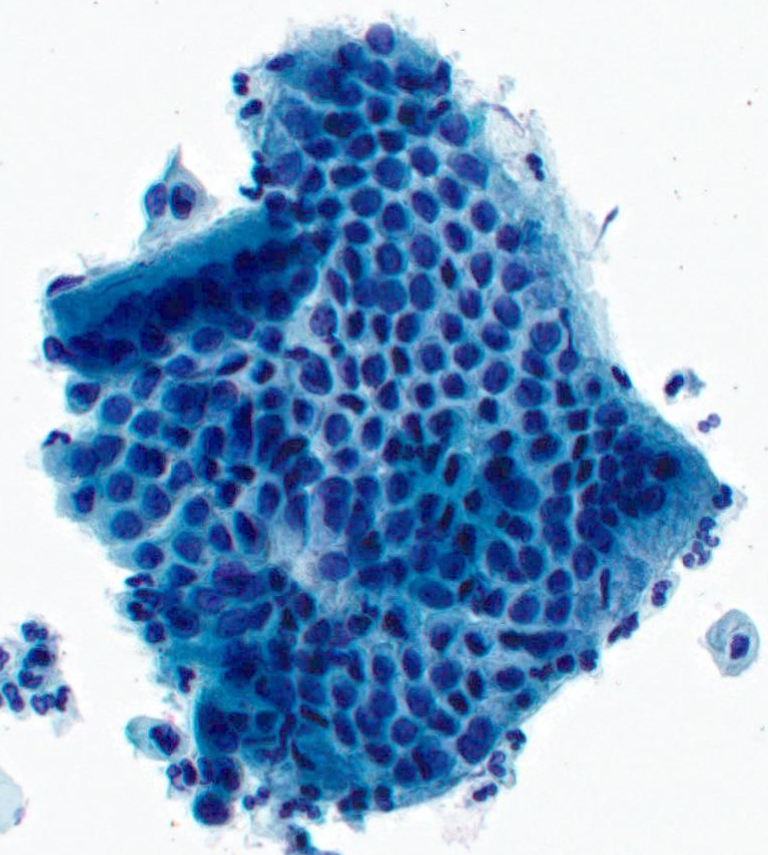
Pap test, light microscopy.
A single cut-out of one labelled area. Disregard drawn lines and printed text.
Finding: endocervical glandular cell(s)
Category: normal cellular component